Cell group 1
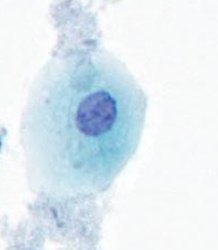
Cervical cytology, Papanicolaou stain.
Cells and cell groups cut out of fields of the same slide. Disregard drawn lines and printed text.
Finding: intermediate squamous cell(s)
Category: normal cellular component
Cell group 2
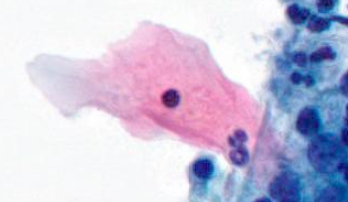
Finding: superficial squamous cell(s)
Category: normal cellular component